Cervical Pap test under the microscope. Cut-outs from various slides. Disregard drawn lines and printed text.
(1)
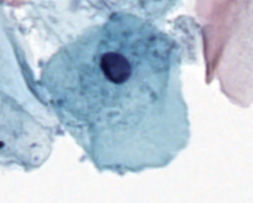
Finding: intermediate squamous cell(s)
Category: normal cellular component
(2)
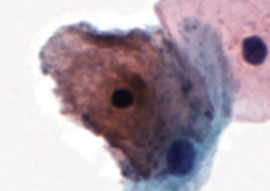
Finding: superficial squamous cell(s)
Category: normal cellular component
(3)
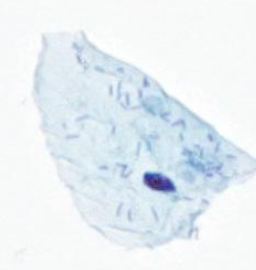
Finding: superficial squamous cell(s)
Category: normal cellular component
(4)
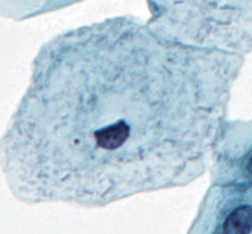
Finding: intermediate squamous cell(s)
Category: normal cellular component
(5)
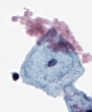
Finding: intermediate squamous cell(s)
Category: normal cellular component
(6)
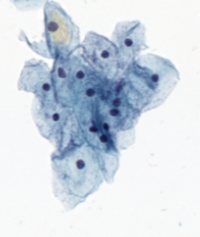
Finding: intermediate squamous cell(s)
Category: normal cellular component